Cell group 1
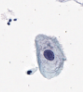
Papanicolaou-stained cervical cytology.
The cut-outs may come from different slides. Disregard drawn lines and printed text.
{"finding": "parabasal cell(s)", "category": "normal cellular component"}
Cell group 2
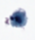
{"finding": "squamous metaplasia", "category": "non-neoplastic finding"}
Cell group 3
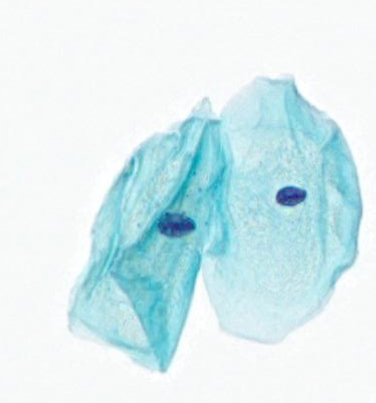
{"finding": "intermediate squamous cell(s)", "category": "normal cellular component"}
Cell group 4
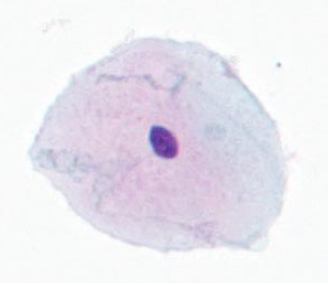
{"finding": "superficial squamous cell(s)", "category": "normal cellular component"}
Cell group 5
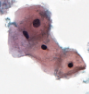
{"finding": "superficial squamous cell(s)", "category": "normal cellular component"}